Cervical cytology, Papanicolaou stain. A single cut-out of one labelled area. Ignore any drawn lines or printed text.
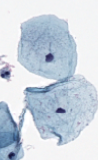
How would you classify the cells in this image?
This shows intermediate squamous cell(s).